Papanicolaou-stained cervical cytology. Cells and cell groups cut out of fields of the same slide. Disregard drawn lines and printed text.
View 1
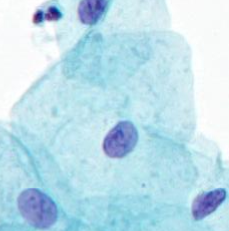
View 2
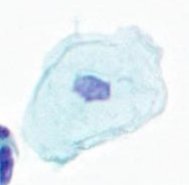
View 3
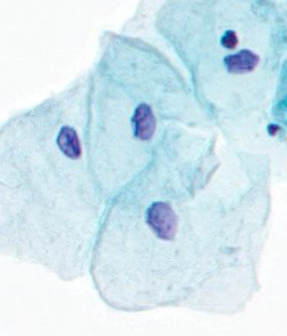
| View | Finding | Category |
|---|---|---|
| 1 | intermediate squamous cell(s) | normal cellular component |
| 2 | intermediate squamous cell(s) | normal cellular component |
| 3 | intermediate squamous cell(s) | normal cellular component |